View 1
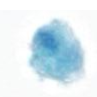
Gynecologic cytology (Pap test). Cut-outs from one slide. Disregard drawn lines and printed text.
This shows Trichomonas vaginalis.
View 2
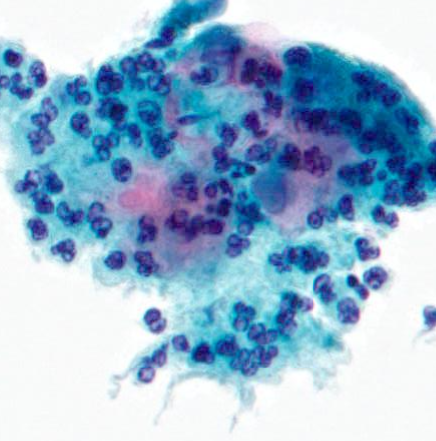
Read as neutrophil(s).
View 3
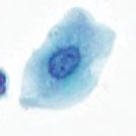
This shows intermediate squamous cell(s).
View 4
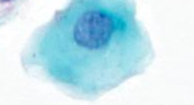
Seen here: intermediate squamous cell(s) (category: normal cellular component).
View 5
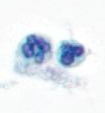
Neutrophil(s).